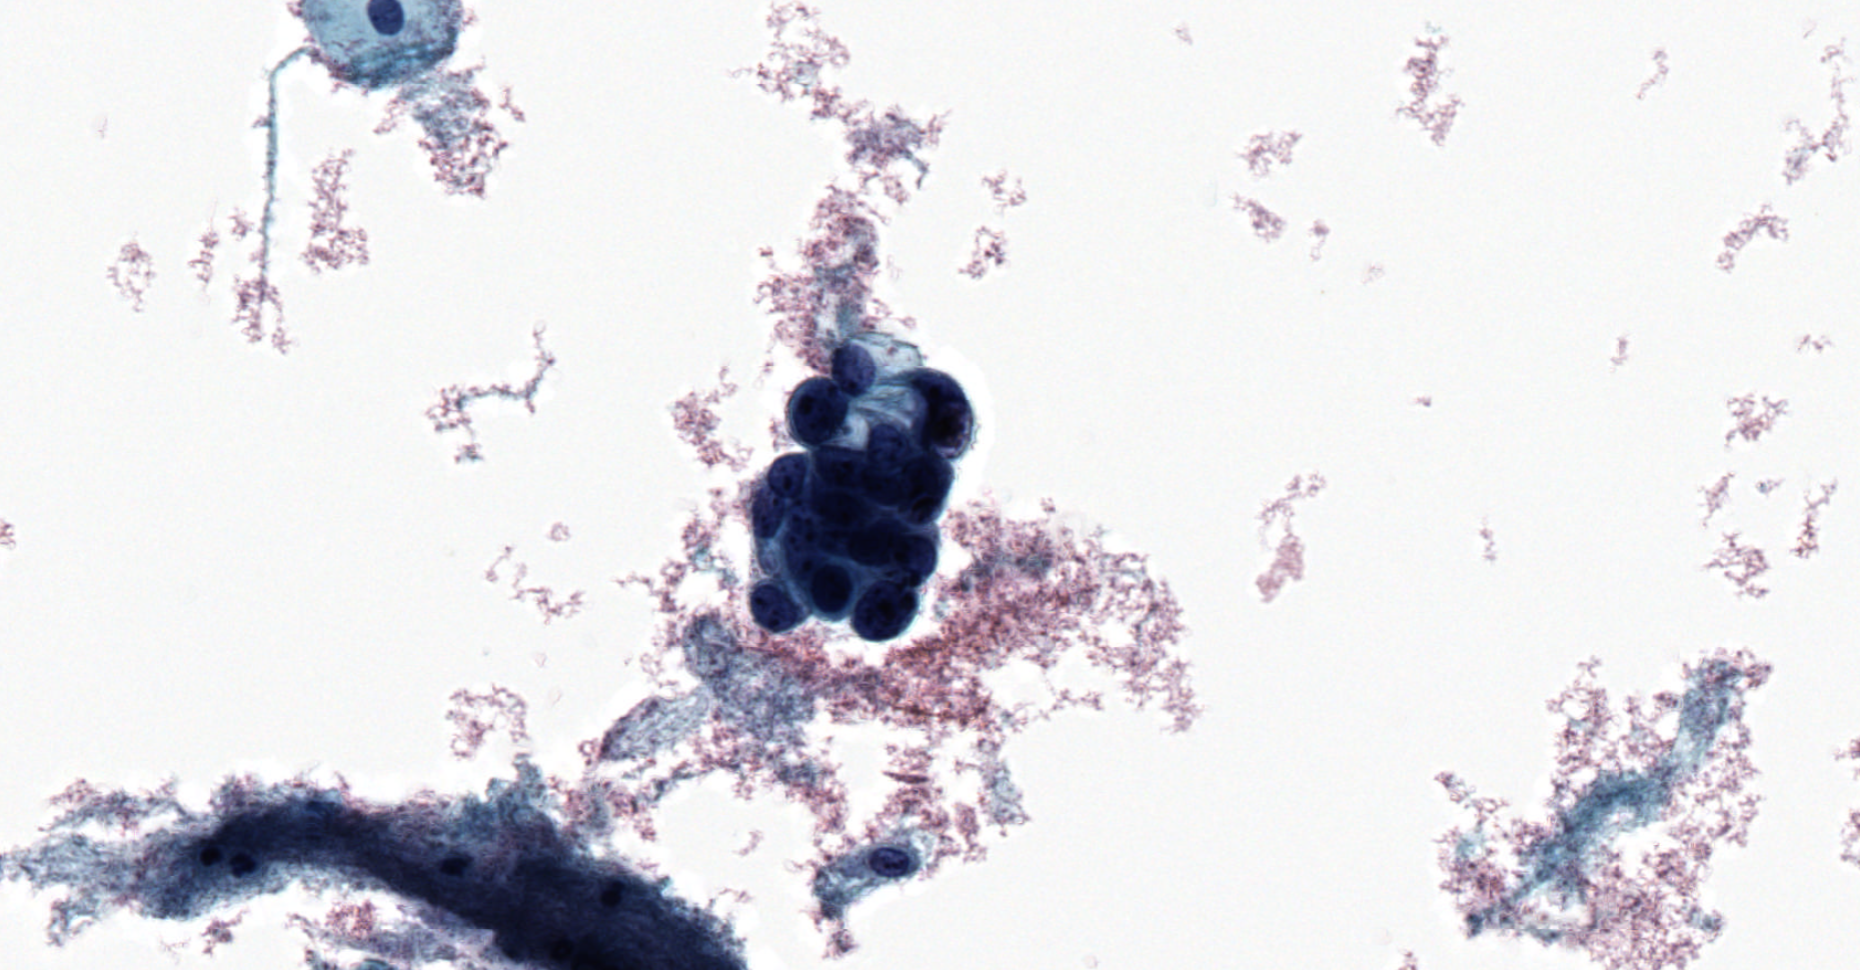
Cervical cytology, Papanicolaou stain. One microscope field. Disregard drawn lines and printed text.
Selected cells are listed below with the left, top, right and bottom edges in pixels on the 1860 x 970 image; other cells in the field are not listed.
Intermediate squamous cell(s) at left=262, top=0, right=511, bottom=125